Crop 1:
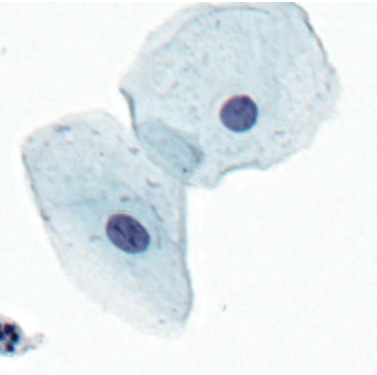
Cervical cytology, Papanicolaou stain.
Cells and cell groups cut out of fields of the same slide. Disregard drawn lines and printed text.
Read as intermediate squamous cell(s).
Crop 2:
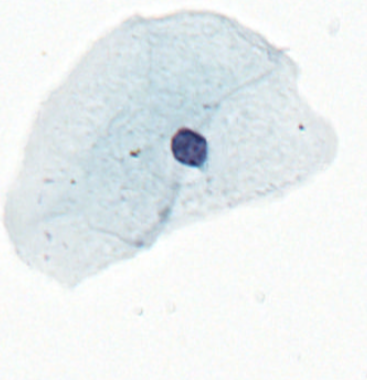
Interpretation: intermediate squamous cell(s).